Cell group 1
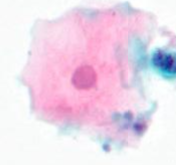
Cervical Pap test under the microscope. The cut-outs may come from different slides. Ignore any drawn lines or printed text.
Superficial squamous cell(s). Category: normal cellular component.
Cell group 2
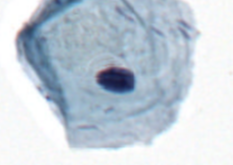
Intermediate squamous cell(s). Category: normal cellular component.
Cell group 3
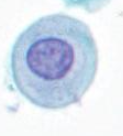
Interpretation: squamous metaplasia.
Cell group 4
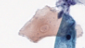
Read as keratotic change.
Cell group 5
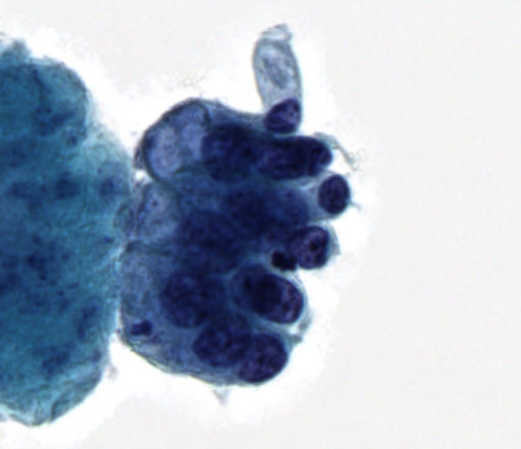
The finding here is endocervical cell(s).
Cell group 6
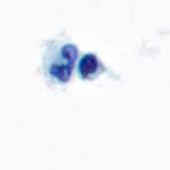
The finding here is neutrophil(s).
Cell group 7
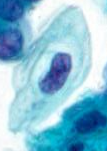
Seen here: low-grade squamous intraepithelial lesion (LSIL) (category: epithelial cell abnormality, squamous).
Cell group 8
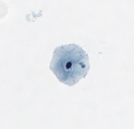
Read as intermediate squamous cell(s).